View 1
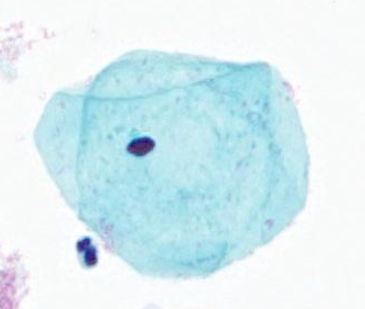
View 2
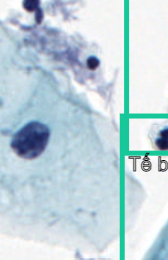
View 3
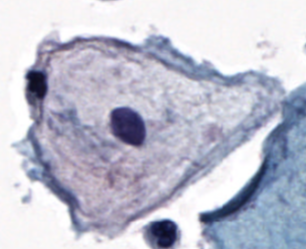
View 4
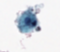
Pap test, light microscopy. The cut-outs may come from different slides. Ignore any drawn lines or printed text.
View 1: superficial squamous cell(s)
View 2: intermediate squamous cell(s)
View 3: superficial squamous cell(s)
View 4: parabasal cell(s)